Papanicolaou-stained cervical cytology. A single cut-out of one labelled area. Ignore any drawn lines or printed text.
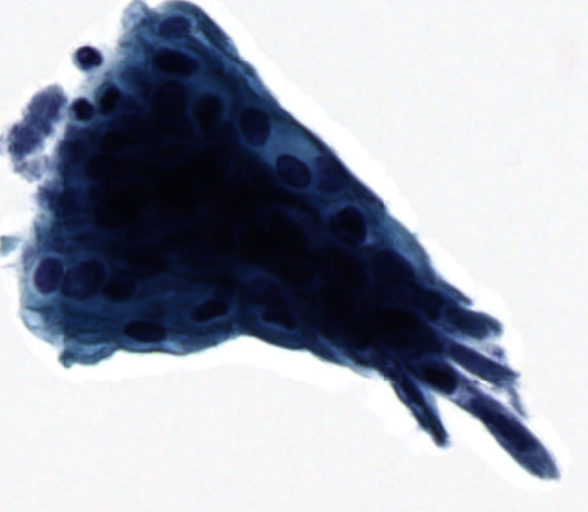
Finding: endocervical glandular cell(s)
Category: normal cellular component